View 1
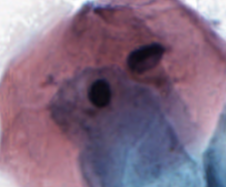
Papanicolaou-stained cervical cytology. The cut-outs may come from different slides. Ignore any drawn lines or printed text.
Finding: superficial squamous cell(s)
Category: normal cellular component
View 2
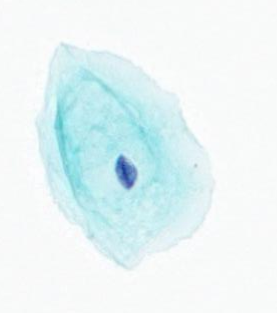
Finding: intermediate squamous cell(s)
Category: normal cellular component
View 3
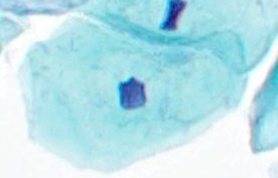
Finding: intermediate squamous cell(s)
Category: normal cellular component
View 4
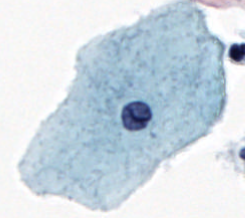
Finding: intermediate squamous cell(s)
Category: normal cellular component